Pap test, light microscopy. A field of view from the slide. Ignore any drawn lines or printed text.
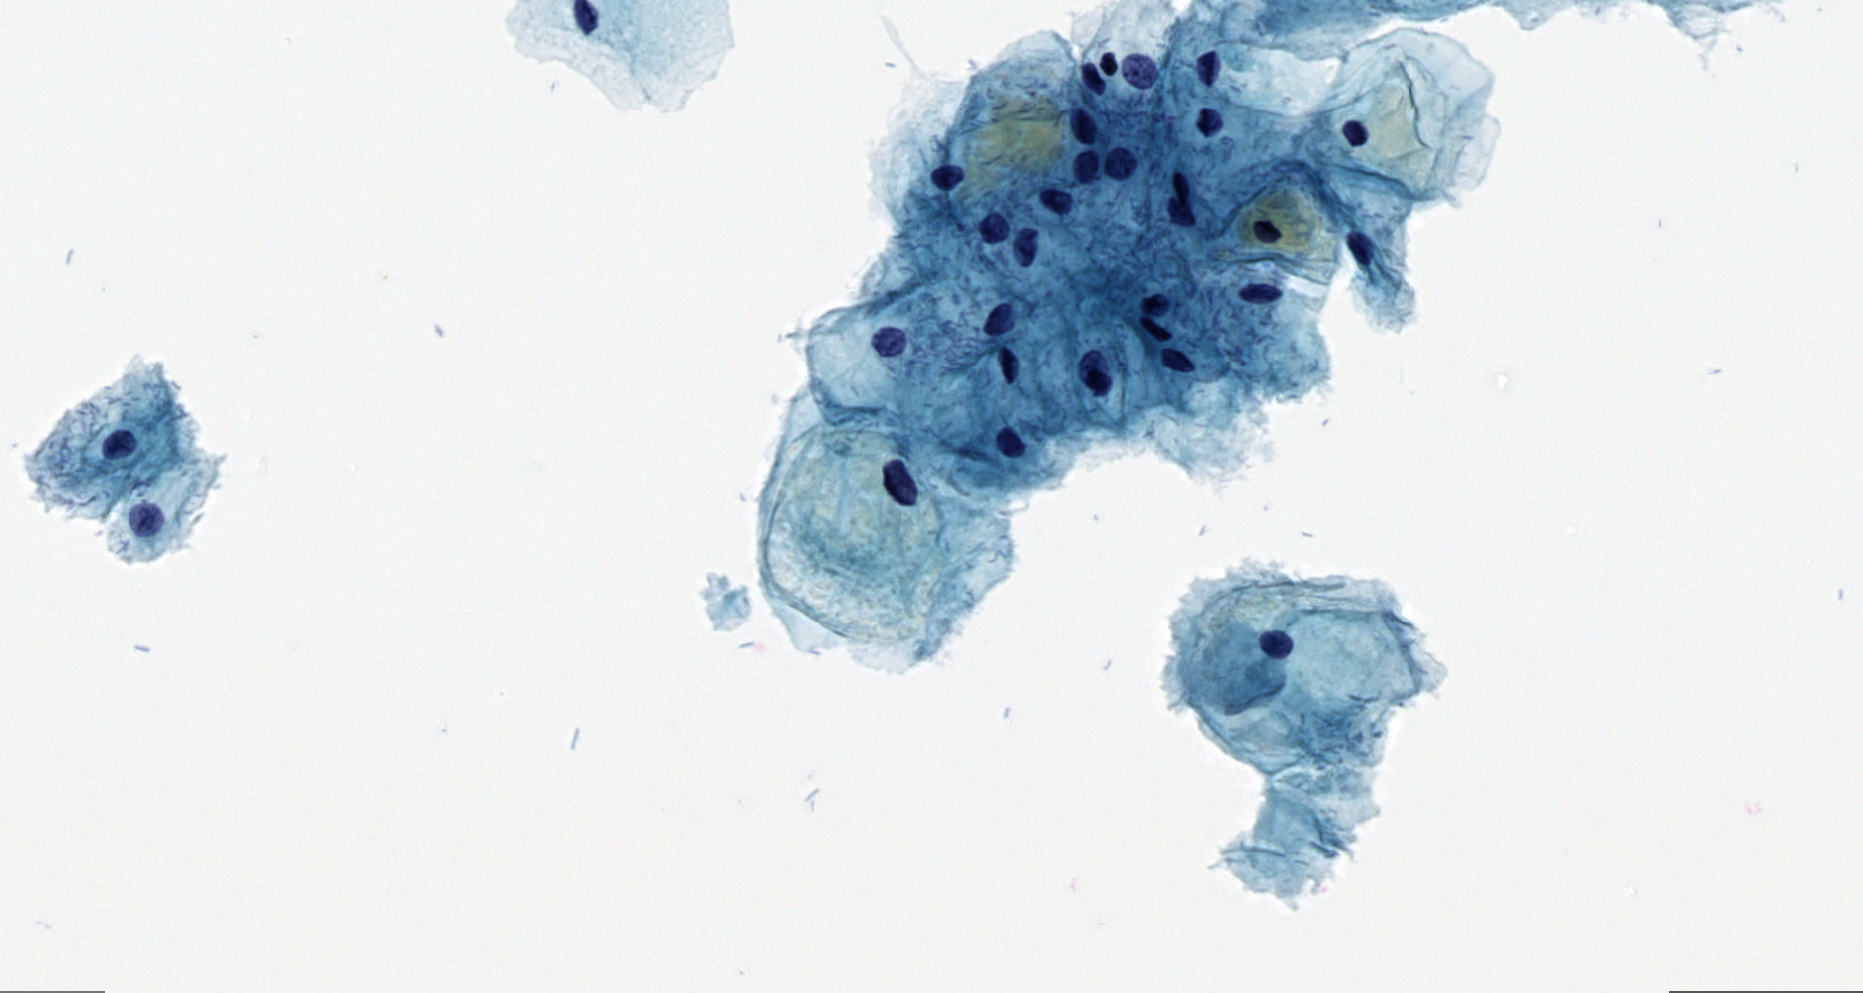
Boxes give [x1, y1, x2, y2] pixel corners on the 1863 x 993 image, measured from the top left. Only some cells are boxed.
- [683, 277, 1063, 702]: intermediate squamous cell(s)
- [1146, 530, 1467, 819]: intermediate squamous cell(s)